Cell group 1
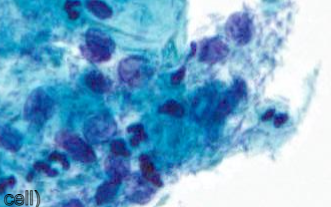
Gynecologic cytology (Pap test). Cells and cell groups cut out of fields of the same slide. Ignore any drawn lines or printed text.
Finding: intermediate squamous cell(s)
Category: normal cellular component
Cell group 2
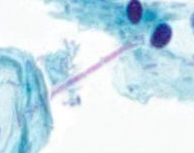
Finding: Candida spp.
Category: organism
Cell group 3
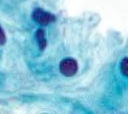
Finding: superficial squamous cell(s)
Category: normal cellular component